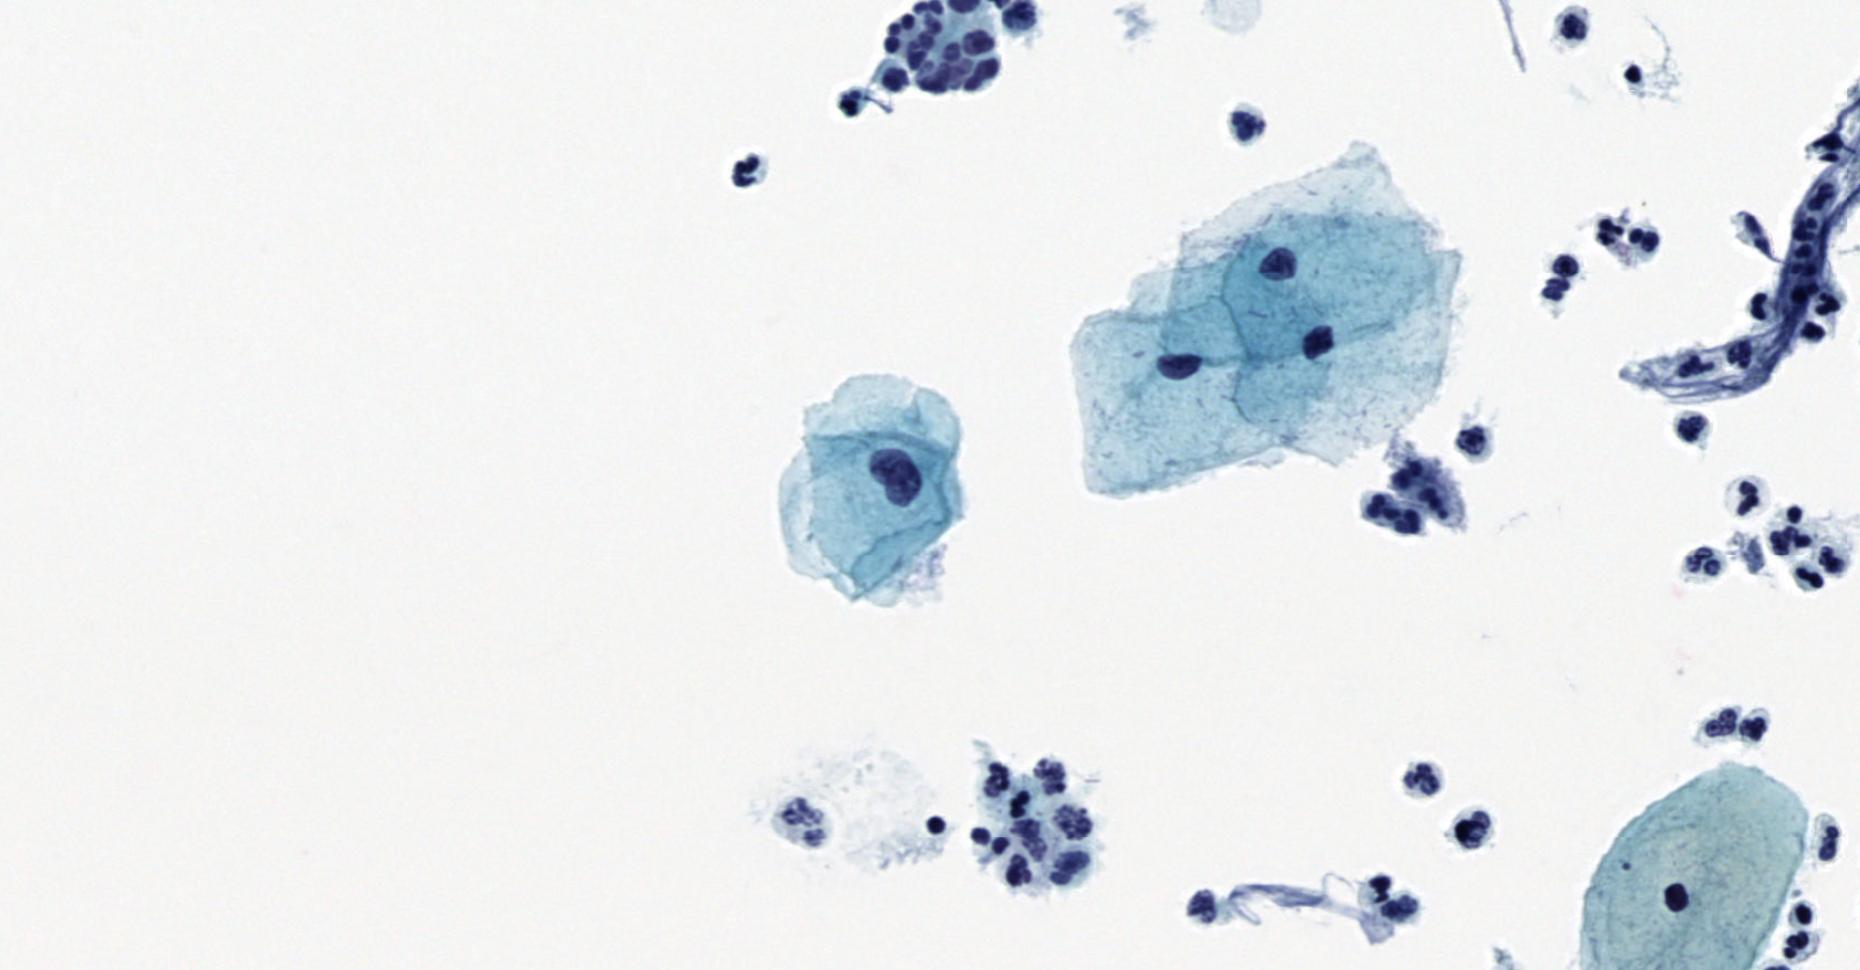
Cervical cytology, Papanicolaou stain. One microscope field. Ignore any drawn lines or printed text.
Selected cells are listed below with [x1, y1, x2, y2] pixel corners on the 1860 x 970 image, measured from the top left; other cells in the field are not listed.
Intermediate squamous cell(s) at [732, 363, 1017, 616]
Intermediate squamous cell(s) at [1051, 184, 1512, 501]